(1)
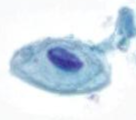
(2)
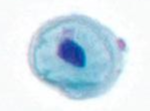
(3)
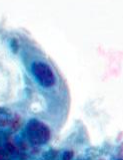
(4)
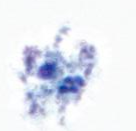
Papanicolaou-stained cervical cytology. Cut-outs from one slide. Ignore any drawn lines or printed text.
Image 1: squamous metaplasia
Image 2: squamous cell(s) with a perinuclear halo
Image 3: atypical squamous cells, cannot exclude HSIL (ASC-H)
Image 4: polymorphonuclear neutrophil(s)